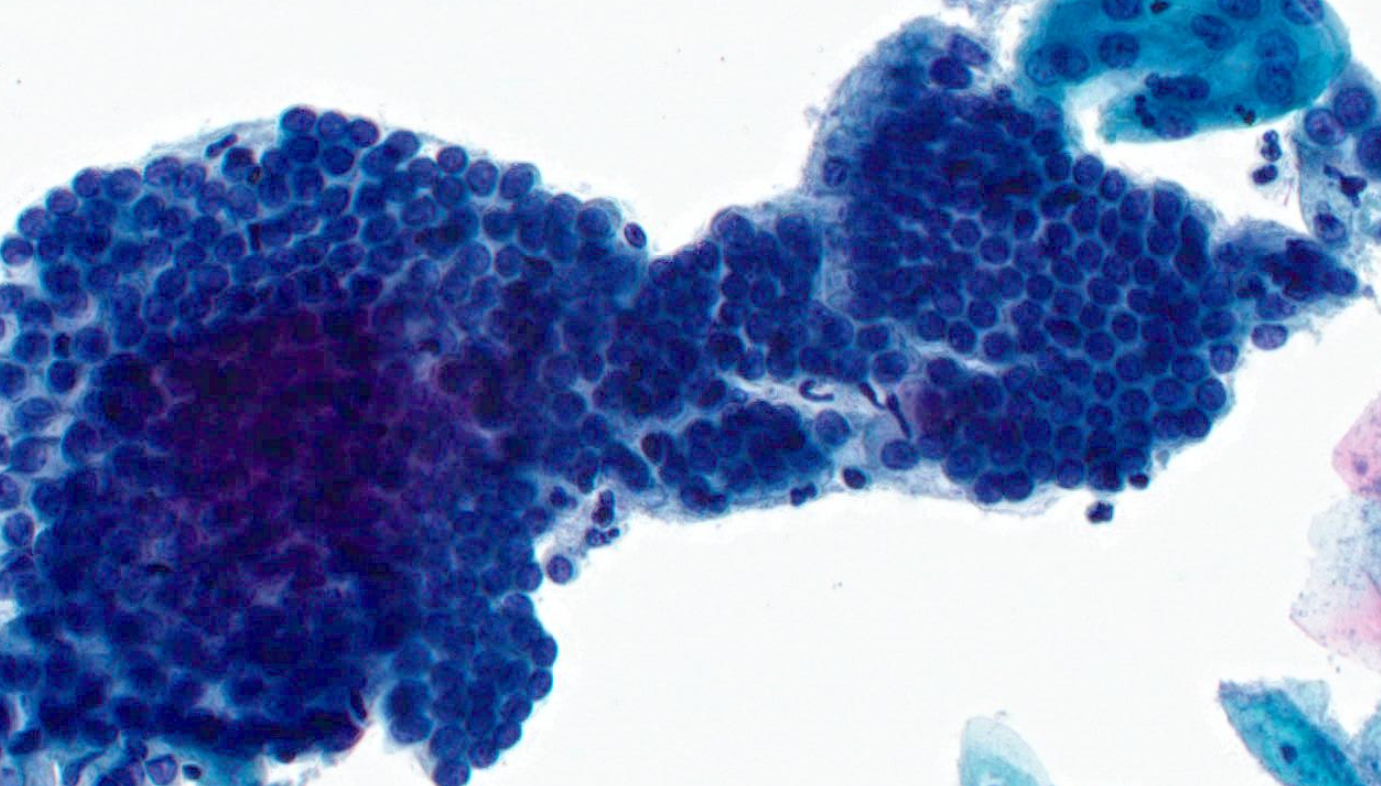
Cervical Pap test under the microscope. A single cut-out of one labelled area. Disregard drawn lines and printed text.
Finding: endocervical cell(s)
Category: normal cellular component